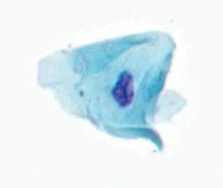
Pap test, light microscopy.
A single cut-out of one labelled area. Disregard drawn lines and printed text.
This shows intermediate squamous cell(s).